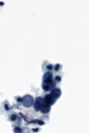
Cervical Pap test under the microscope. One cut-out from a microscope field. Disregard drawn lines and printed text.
Finding: atypical squamous cells, cannot exclude HSIL (ASC-H)
Category: epithelial cell abnormality, squamous